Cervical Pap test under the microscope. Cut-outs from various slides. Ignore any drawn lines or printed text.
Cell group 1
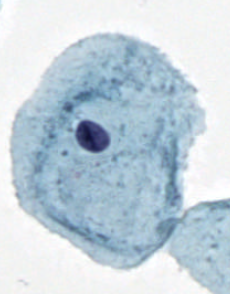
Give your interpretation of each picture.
Seen here: intermediate squamous cell(s) (category: normal cellular component).
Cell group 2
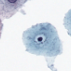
Squamous cell(s) with a perinuclear halo.
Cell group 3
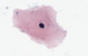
The finding here is superficial squamous cell(s).
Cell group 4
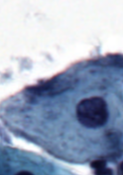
Intermediate squamous cell(s). Category: normal cellular component.
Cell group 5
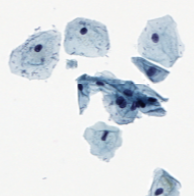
Seen here: intermediate squamous cell(s) (category: normal cellular component).